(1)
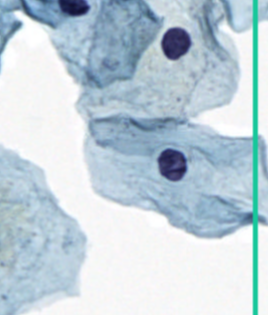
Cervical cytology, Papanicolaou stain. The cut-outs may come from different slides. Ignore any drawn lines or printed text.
Interpretation: intermediate squamous cell(s).
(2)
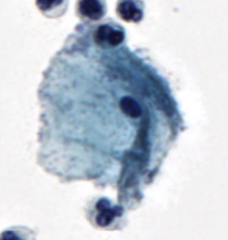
This shows shift in flora suggestive of bacterial vaginosis.
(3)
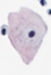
Superficial squamous cell(s). Category: normal cellular component.
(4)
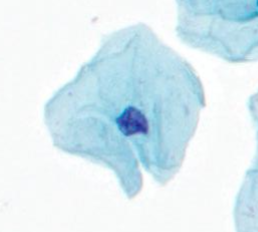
Seen here: intermediate squamous cell(s) (category: normal cellular component).
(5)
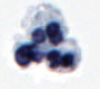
This shows polymorphonuclear neutrophil(s).